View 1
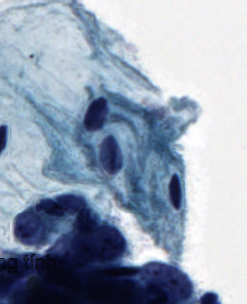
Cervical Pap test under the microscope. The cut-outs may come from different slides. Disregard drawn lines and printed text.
Finding: intermediate squamous cell(s)
Category: normal cellular component
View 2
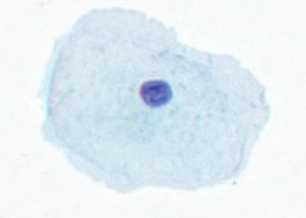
Finding: intermediate squamous cell(s)
Category: normal cellular component
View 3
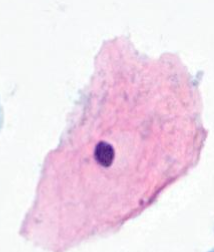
Finding: superficial squamous cell(s)
Category: normal cellular component
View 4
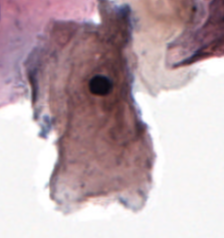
Finding: superficial squamous cell(s)
Category: normal cellular component
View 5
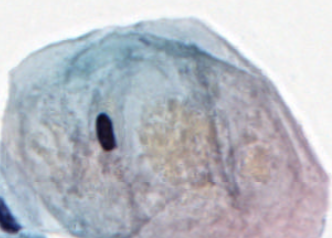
Finding: superficial squamous cell(s)
Category: normal cellular component
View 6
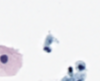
Finding: Trichomonas vaginalis
Category: organism